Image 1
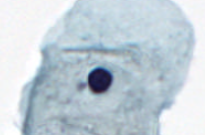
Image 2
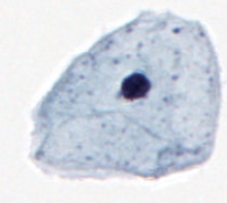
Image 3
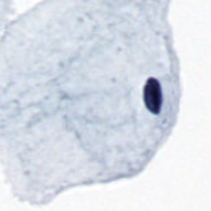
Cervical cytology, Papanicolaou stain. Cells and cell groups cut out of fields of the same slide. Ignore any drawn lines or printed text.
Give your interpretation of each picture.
Image 1: superficial squamous cell(s)
Image 2: superficial squamous cell(s)
Image 3: superficial squamous cell(s)